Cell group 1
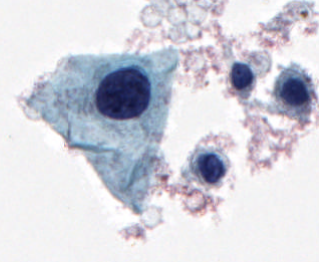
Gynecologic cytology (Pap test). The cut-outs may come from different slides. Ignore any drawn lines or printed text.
ASC-H. Category: epithelial cell abnormality, squamous.
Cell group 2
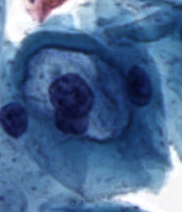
Low-grade squamous intraepithelial lesion (LSIL).
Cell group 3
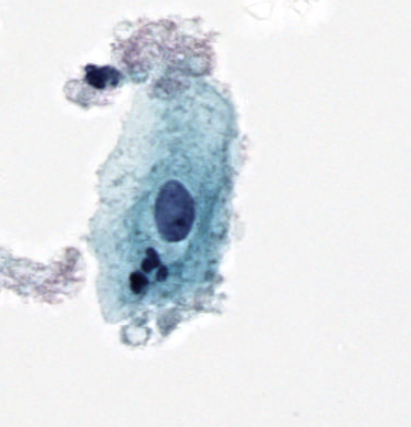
This shows Gardnerella vaginalis (shift in flora suggestive of bacterial vaginosis).
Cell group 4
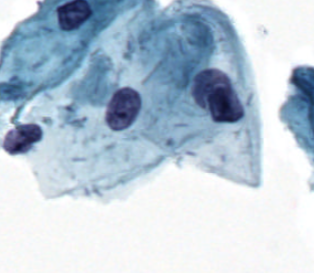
Interpretation: intermediate squamous cell(s).
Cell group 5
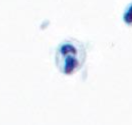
This shows neutrophil(s).